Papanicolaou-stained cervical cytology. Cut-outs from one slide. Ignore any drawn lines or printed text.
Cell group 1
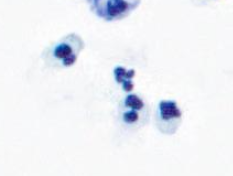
Read as neutrophil(s).
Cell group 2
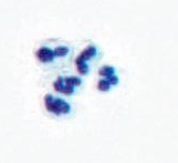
Interpretation: neutrophil(s).
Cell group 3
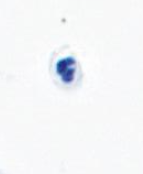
Interpretation: neutrophil(s).